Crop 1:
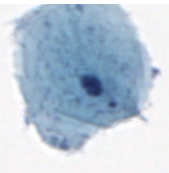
Gynecologic cytology (Pap test).
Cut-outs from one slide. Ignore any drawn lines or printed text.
Superficial squamous cell(s). Category: normal cellular component.
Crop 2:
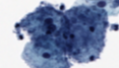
Gardnerella vaginalis (shift in flora suggestive of bacterial vaginosis).
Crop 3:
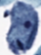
Gardnerella vaginalis (shift in flora suggestive of bacterial vaginosis).
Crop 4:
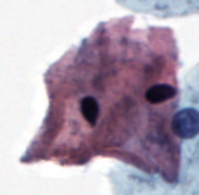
Superficial squamous cell(s). Category: normal cellular component.
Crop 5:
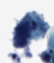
Read as Gardnerella vaginalis (shift in flora suggestive of bacterial vaginosis).
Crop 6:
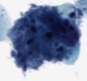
Seen here: Gardnerella vaginalis (shift in flora suggestive of bacterial vaginosis) (category: organism).